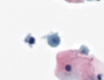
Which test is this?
Cervical Pap test under the microscope.
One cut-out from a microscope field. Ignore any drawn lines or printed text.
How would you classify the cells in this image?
Trichomonas vaginalis. Category: organism.